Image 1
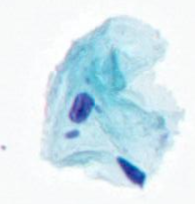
Pap test, light microscopy.
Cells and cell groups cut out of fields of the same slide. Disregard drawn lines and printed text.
Intermediate squamous cell(s).
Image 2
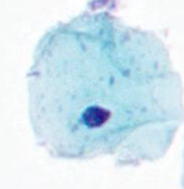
Intermediate squamous cell(s). Category: normal cellular component.
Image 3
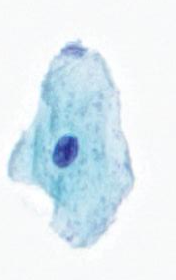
Intermediate squamous cell(s). Category: normal cellular component.